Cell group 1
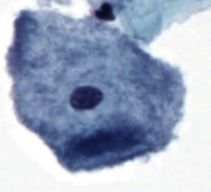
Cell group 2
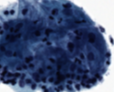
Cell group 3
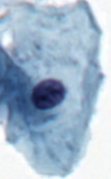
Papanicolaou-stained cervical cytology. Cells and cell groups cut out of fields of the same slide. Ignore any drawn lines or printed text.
Cell group 1: shift in flora suggestive of bacterial vaginosis
Cell group 2: polymorphonuclear neutrophil(s)
Cell group 3: intermediate squamous cell(s)